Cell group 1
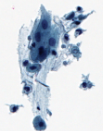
Cervical Pap test under the microscope.
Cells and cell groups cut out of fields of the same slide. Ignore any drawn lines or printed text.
Read as parabasal cell(s).
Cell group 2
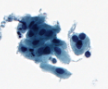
Seen here: squamous metaplasia (category: non-neoplastic finding).
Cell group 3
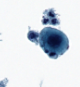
Parabasal cell(s). Category: normal cellular component.
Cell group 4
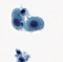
This shows parabasal cell(s).
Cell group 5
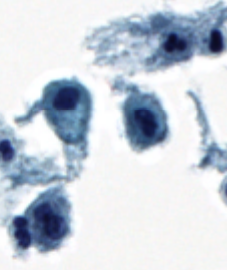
This shows parabasal cell(s).